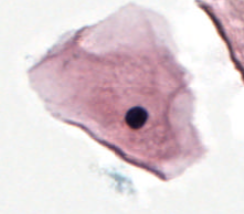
Cervical cytology, Papanicolaou stain.
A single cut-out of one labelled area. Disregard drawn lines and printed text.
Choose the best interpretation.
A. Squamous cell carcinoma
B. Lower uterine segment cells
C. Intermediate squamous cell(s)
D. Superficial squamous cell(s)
D. Superficial squamous cell(s)